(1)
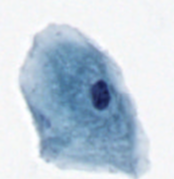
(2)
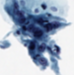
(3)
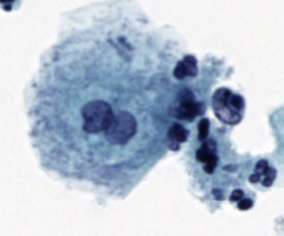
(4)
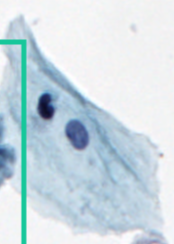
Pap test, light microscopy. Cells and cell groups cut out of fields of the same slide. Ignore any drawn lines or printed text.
Image 1: intermediate squamous cell(s)
Image 2: squamous cell(s) with repair
Image 3: intermediate squamous cell(s)
Image 4: intermediate squamous cell(s)